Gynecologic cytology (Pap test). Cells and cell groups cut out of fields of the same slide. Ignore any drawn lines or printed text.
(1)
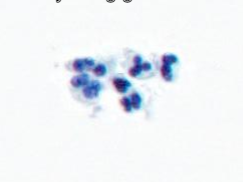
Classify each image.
The finding here is polymorphonuclear neutrophil(s).
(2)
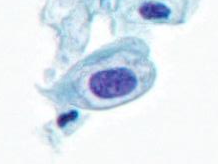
Read as ASC-H.
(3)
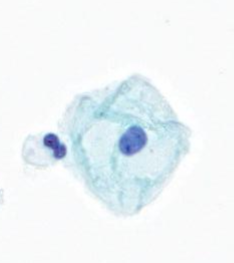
Seen here: intermediate squamous cell(s) (category: normal cellular component).
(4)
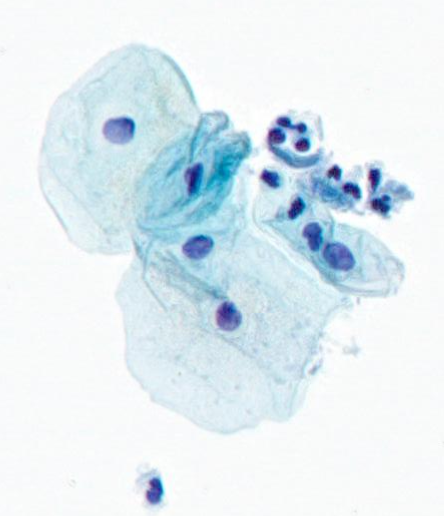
Seen here: intermediate squamous cell(s) (category: normal cellular component).
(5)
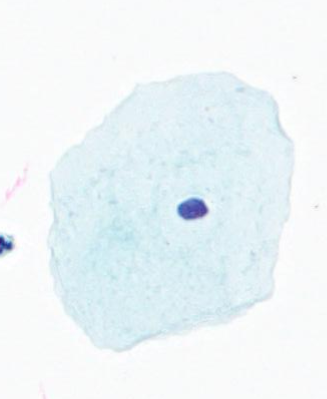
Read as superficial squamous cell(s).
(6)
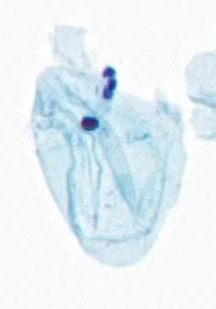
Superficial squamous cell(s).